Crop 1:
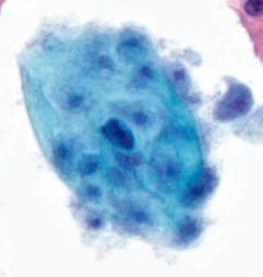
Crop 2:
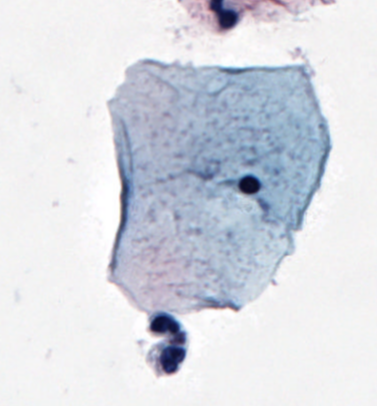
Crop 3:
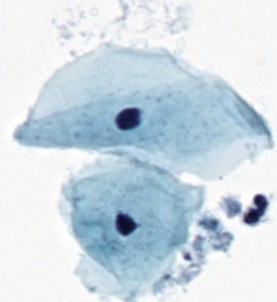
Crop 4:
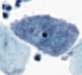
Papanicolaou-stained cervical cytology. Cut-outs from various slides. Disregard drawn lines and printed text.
Crop 1: Trichomonas vaginalis
Crop 2: superficial squamous cell(s)
Crop 3: superficial squamous cell(s)
Crop 4: Gardnerella vaginalis